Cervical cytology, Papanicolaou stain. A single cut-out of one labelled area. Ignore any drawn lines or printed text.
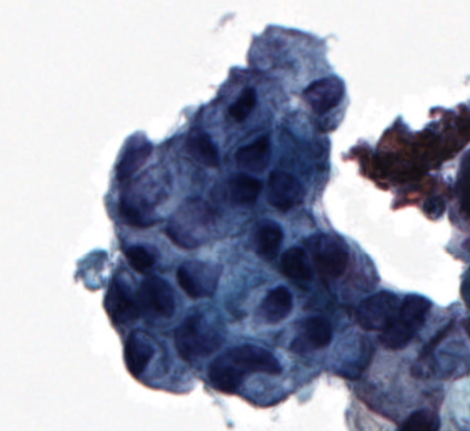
{"finding": "endocervical cell(s)", "category": "normal cellular component"}